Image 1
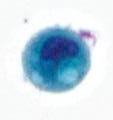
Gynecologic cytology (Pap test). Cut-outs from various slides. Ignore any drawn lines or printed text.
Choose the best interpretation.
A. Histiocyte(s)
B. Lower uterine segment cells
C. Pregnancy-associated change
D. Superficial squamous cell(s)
A. Histiocyte(s)
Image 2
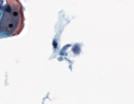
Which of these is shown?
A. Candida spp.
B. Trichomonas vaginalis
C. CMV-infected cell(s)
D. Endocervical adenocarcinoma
B. Trichomonas vaginalis
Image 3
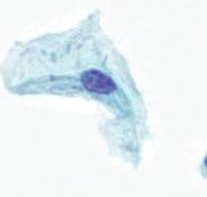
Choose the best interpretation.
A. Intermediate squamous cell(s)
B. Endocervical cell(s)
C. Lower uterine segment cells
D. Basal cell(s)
A. Intermediate squamous cell(s)